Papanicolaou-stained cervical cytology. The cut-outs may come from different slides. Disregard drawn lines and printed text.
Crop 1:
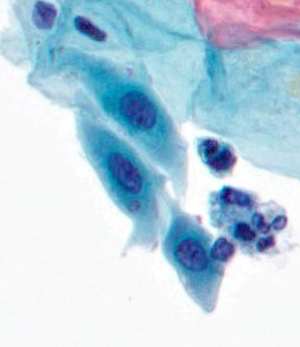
Squamous metaplasia.
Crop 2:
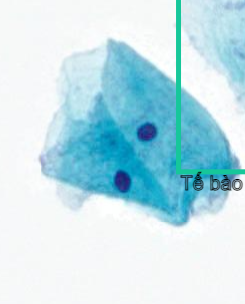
Superficial squamous cell(s). Category: normal cellular component.